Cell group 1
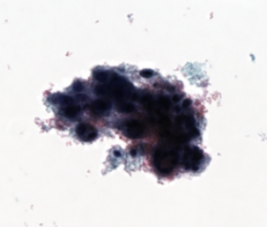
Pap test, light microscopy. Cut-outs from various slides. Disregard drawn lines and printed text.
{"finding": "squamous cell carcinoma", "category": "epithelial cell abnormality, squamous"}
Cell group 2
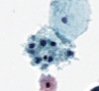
{"finding": "neutrophil(s)"}
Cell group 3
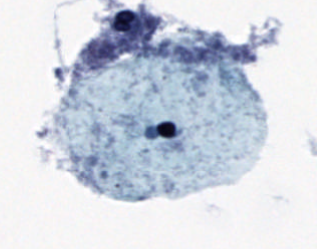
{"finding": "Gardnerella vaginalis", "category": "organism"}
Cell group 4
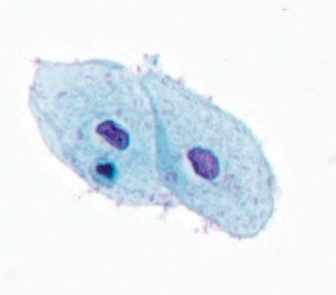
{"finding": "intermediate squamous cell(s)", "category": "normal cellular component"}
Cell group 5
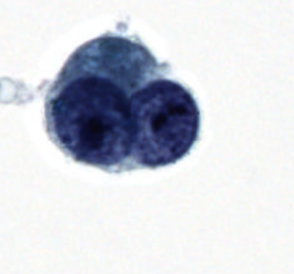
{"finding": "atypical endocervical cells, NOS", "category": "epithelial cell abnormality, glandular"}